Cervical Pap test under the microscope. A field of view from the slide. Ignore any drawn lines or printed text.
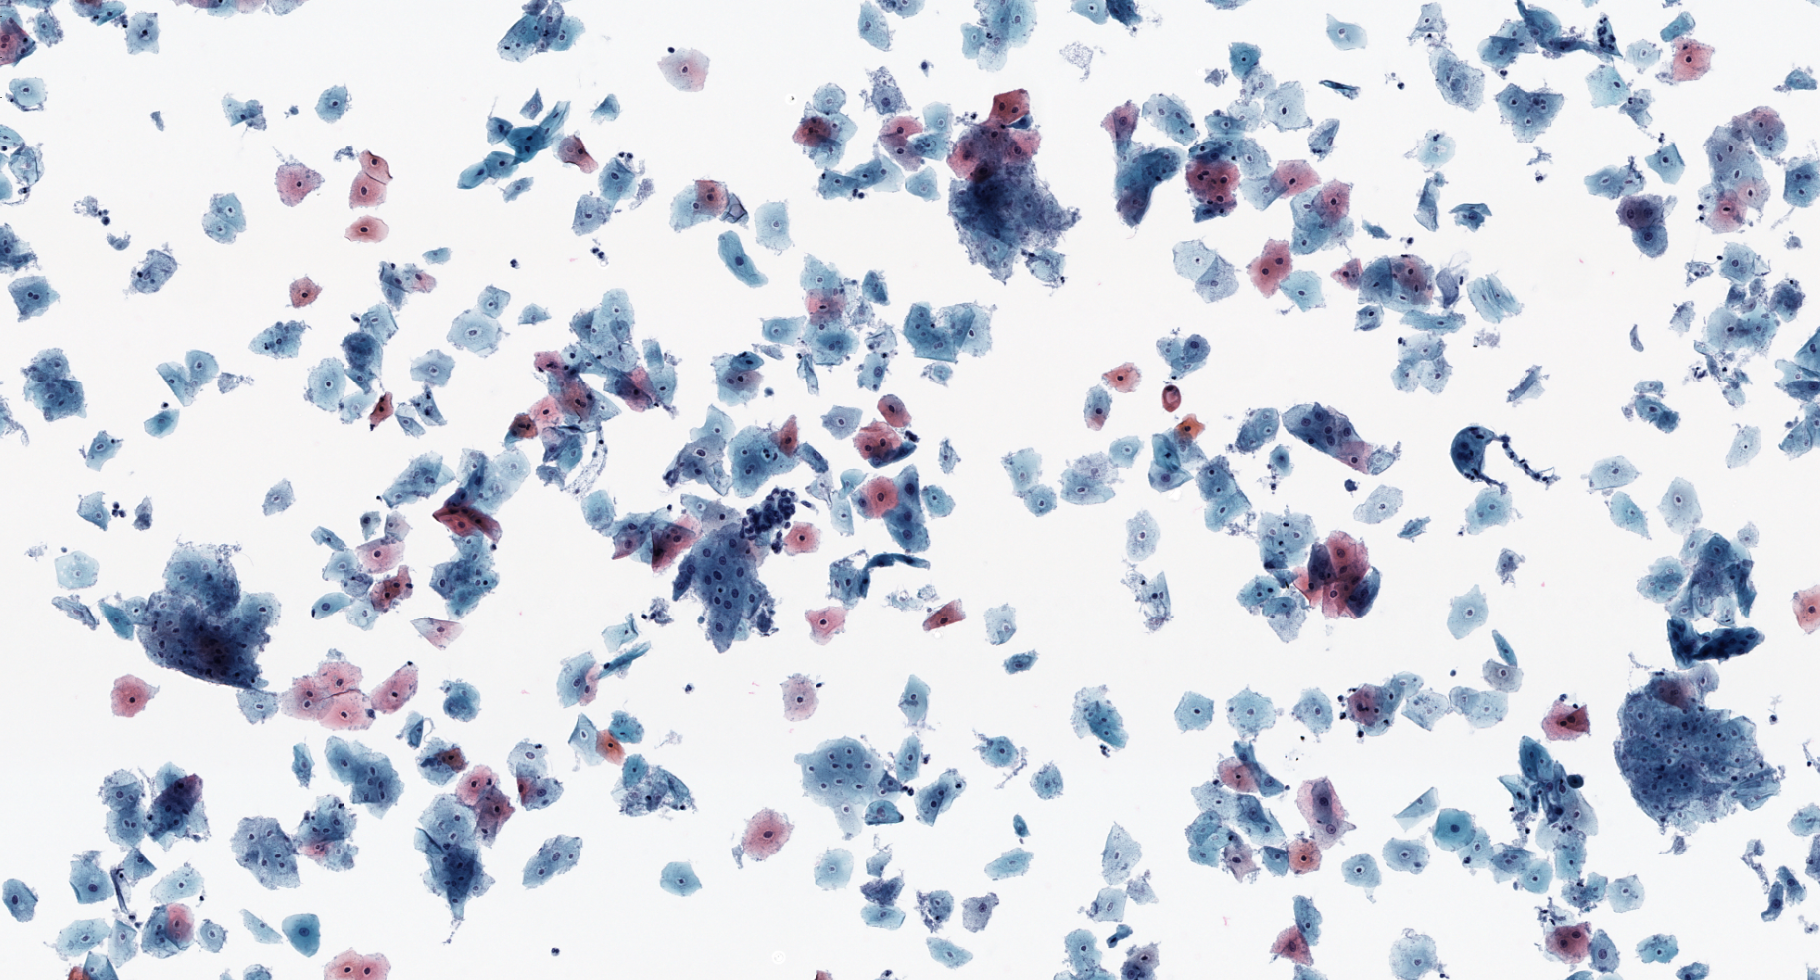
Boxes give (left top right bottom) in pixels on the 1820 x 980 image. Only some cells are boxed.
Squamous cell(s) with a perinuclear halo at (185 183 274 253)
Squamous cell(s) with a perinuclear halo at (388 329 480 414)
Squamous cell(s) with a perinuclear halo at (777 714 909 837)
Squamous cell(s) with a perinuclear halo at (788 596 864 654)
Squamous cell(s) with a perinuclear halo at (1042 460 1124 520)
Squamous cell(s) with a perinuclear halo at (1320 832 1392 903)
Squamous cell(s) with a perinuclear halo at (1403 563 1529 660)